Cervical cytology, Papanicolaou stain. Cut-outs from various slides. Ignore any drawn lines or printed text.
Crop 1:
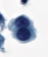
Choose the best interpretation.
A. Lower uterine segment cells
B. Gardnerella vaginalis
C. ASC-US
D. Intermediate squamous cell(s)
C. ASC-US
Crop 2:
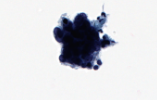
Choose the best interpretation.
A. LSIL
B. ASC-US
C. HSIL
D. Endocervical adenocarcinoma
C. HSIL
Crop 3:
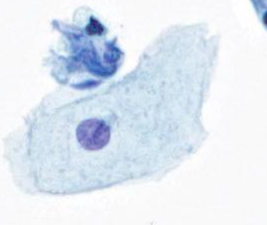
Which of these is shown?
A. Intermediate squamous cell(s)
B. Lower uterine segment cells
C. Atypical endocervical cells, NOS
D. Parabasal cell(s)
A. Intermediate squamous cell(s)